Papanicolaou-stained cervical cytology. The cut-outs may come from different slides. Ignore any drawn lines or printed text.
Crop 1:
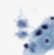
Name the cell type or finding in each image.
This shows Trichomonas vaginalis.
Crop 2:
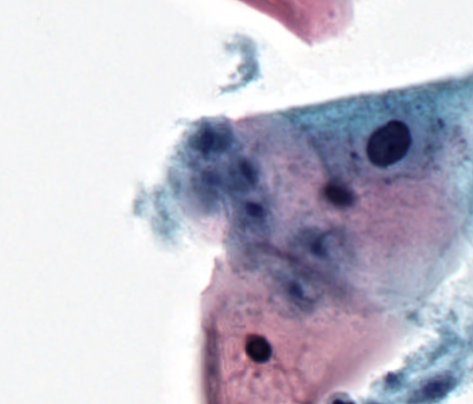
Interpretation: Trichomonas vaginalis.
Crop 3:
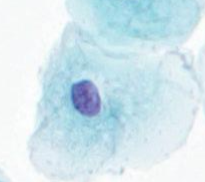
The finding here is intermediate squamous cell(s).
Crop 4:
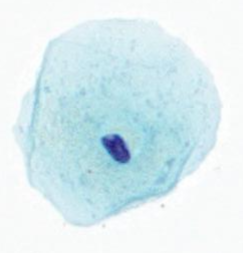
The finding here is superficial squamous cell(s).
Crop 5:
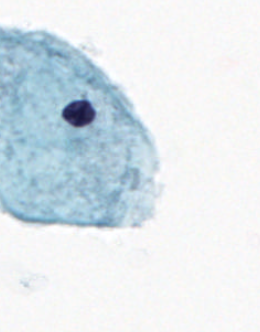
Read as intermediate squamous cell(s).
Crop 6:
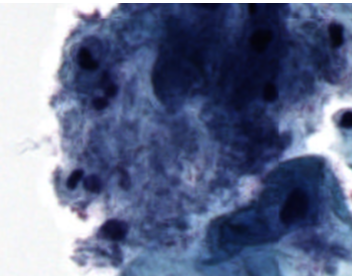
Seen here: Gardnerella vaginalis (shift in flora suggestive of bacterial vaginosis) (category: organism).